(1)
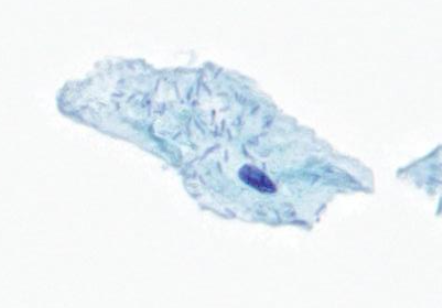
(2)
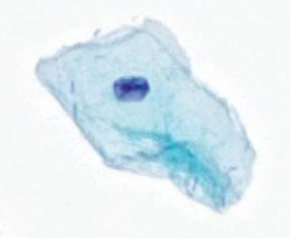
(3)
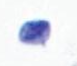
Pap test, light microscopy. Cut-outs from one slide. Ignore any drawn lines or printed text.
Image 1: intermediate squamous cell(s)
Image 2: intermediate squamous cell(s)
Image 3: lymphocyte(s)